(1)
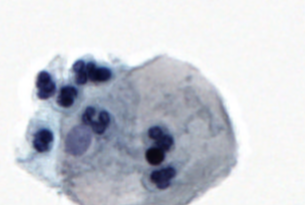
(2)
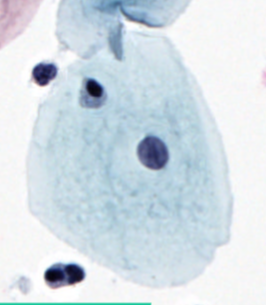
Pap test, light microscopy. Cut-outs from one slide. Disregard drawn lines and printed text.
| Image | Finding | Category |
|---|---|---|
| 1 | superficial squamous cell(s) | normal cellular component |
| 2 | intermediate squamous cell(s) | normal cellular component |